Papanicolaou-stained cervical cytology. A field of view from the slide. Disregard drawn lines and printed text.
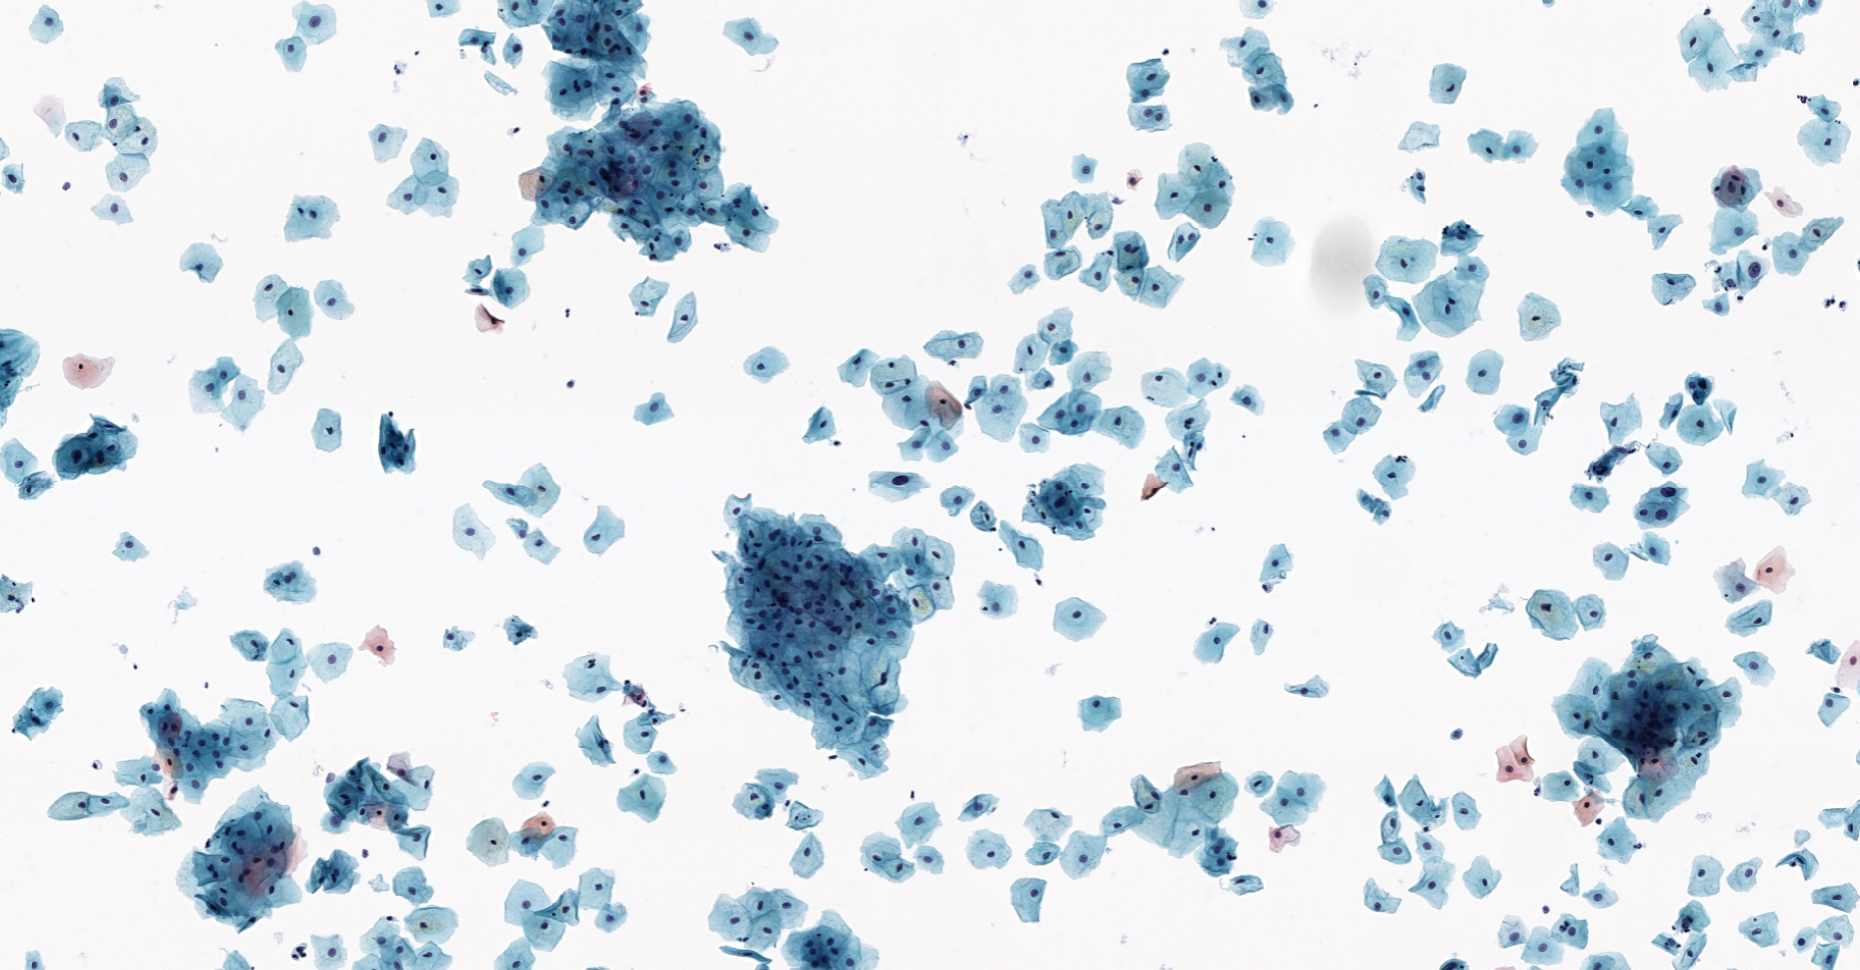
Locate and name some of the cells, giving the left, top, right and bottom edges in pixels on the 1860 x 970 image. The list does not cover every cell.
1. ASC-US: left=852, top=438, right=944, bottom=530